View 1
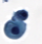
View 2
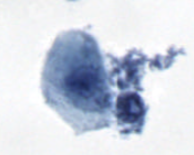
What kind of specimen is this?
Gynecologic cytology (Pap test).
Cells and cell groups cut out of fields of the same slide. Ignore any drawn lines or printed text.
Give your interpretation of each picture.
View 1: parabasal cell(s)
View 2: parabasal cell(s)